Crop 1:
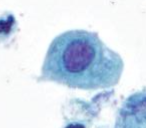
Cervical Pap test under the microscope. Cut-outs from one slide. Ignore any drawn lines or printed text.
{"finding": "ASC-US", "category": "epithelial cell abnormality, squamous"}
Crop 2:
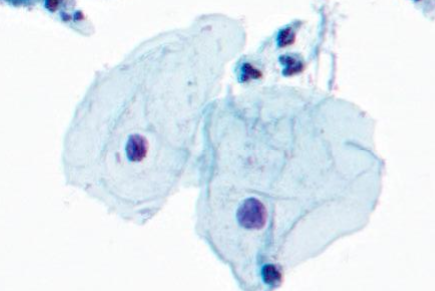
{"finding": "intermediate squamous cell(s)", "category": "normal cellular component"}
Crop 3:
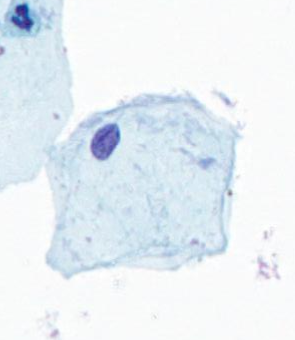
{"finding": "intermediate squamous cell(s)", "category": "normal cellular component"}
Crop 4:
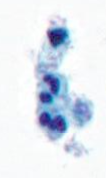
{"finding": "neutrophil(s)"}